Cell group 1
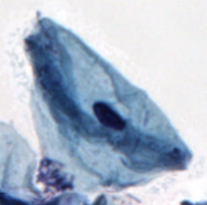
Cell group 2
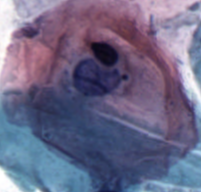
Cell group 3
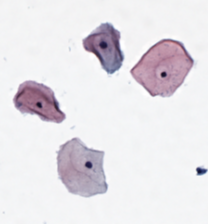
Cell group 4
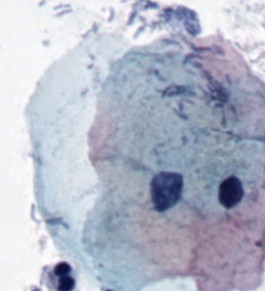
Cervical Pap test under the microscope.
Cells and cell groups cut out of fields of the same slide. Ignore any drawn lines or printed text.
Cell group 1: intermediate squamous cell(s)
Cell group 2: atypical squamous cells of undetermined significance (ASC-US)
Cell group 3: superficial squamous cell(s)
Cell group 4: intermediate squamous cell(s)